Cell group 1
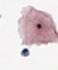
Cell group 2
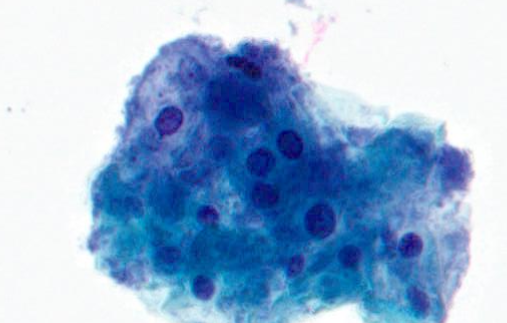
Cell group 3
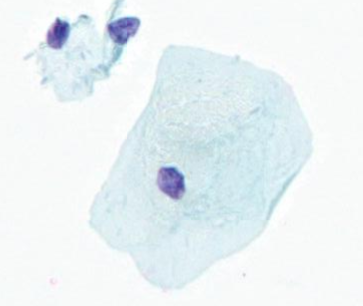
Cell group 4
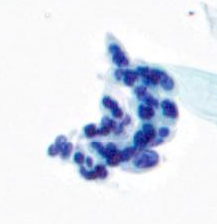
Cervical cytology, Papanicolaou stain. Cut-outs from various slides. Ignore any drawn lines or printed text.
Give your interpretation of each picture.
Cell group 1: superficial squamous cell(s)
Cell group 2: shift in flora suggestive of bacterial vaginosis
Cell group 3: intermediate squamous cell(s)
Cell group 4: polymorphonuclear neutrophil(s)